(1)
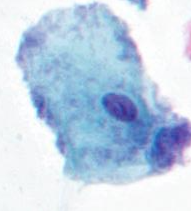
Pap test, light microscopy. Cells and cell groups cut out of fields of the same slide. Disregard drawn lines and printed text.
Finding: intermediate squamous cell(s)
Category: normal cellular component
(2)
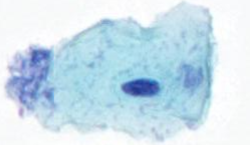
Finding: superficial squamous cell(s)
Category: normal cellular component